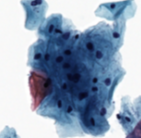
Papanicolaou-stained cervical cytology.
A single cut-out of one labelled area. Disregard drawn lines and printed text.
The finding here is intermediate squamous cell(s).